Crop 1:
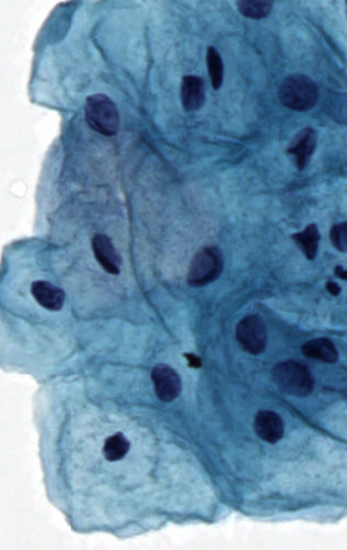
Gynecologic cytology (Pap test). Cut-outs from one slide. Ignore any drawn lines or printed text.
Finding: intermediate squamous cell(s)
Category: normal cellular component
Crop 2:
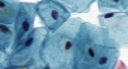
Finding: intermediate squamous cell(s)
Category: normal cellular component
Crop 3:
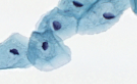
Finding: intermediate squamous cell(s)
Category: normal cellular component
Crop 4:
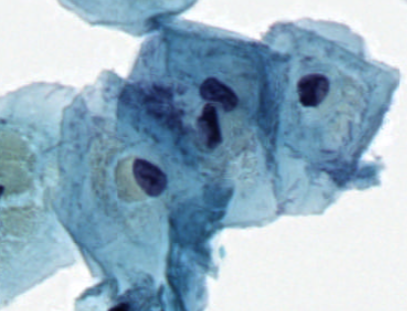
Finding: intermediate squamous cell(s)
Category: normal cellular component